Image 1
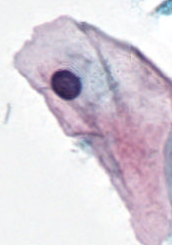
Pap test, light microscopy.
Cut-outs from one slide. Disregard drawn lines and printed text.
{"finding": "superficial squamous cell(s)", "category": "normal cellular component"}
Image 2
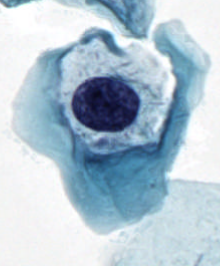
{"finding": "LSIL", "category": "epithelial cell abnormality, squamous"}
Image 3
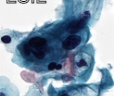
{"finding": "LSIL", "category": "epithelial cell abnormality, squamous"}
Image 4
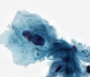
{"finding": "LSIL", "category": "epithelial cell abnormality, squamous"}
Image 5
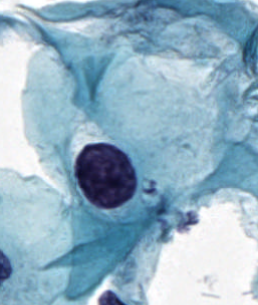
{"finding": "LSIL", "category": "epithelial cell abnormality, squamous"}
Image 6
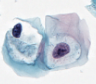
{"finding": "LSIL", "category": "epithelial cell abnormality, squamous"}
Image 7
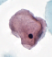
{"finding": "superficial squamous cell(s)", "category": "normal cellular component"}
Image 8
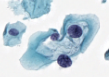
{"finding": "LSIL", "category": "epithelial cell abnormality, squamous"}